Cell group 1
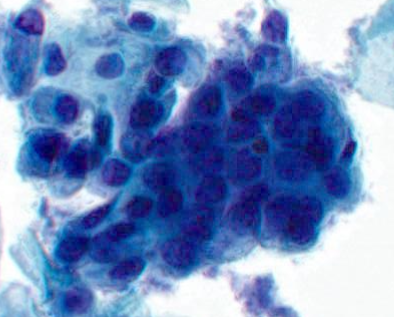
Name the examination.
Pap test, light microscopy.
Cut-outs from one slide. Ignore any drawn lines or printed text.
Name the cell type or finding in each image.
The finding here is endocervical glandular cell(s).
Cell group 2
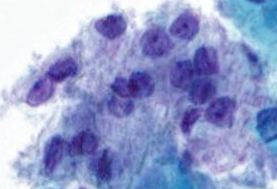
Endocervical glandular cell(s).
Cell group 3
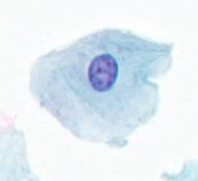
Interpretation: intermediate squamous cell(s).
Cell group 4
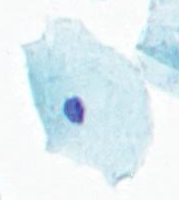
Read as intermediate squamous cell(s).
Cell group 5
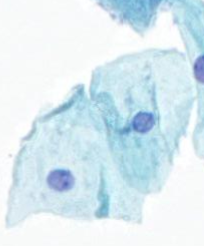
Intermediate squamous cell(s).
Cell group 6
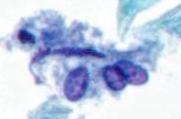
Interpretation: endocervical glandular cell(s).
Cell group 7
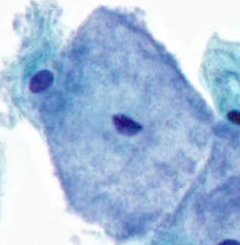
This shows shift in flora suggestive of bacterial vaginosis.
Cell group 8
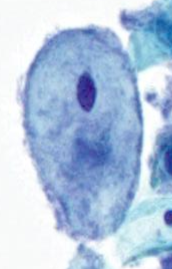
Shift in flora suggestive of bacterial vaginosis.